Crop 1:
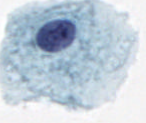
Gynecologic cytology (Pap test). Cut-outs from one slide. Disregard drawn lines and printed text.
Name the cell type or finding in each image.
This shows intermediate squamous cell(s).
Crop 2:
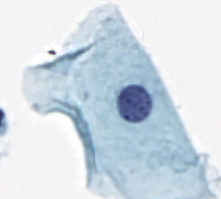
Intermediate squamous cell(s).
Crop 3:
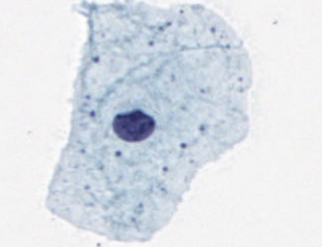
This shows intermediate squamous cell(s).
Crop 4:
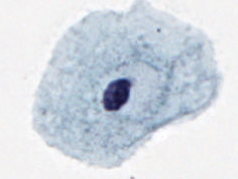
Interpretation: intermediate squamous cell(s).